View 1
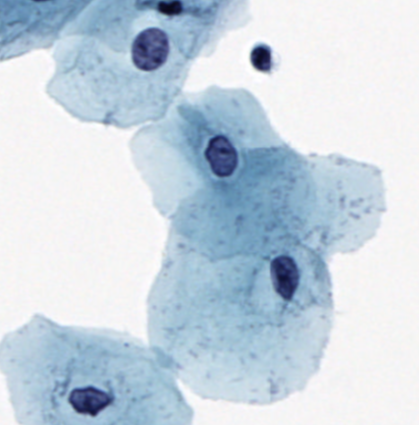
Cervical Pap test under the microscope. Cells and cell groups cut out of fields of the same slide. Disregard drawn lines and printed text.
Intermediate squamous cell(s). Category: normal cellular component.
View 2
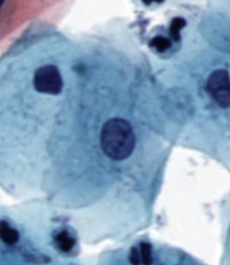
Intermediate squamous cell(s).
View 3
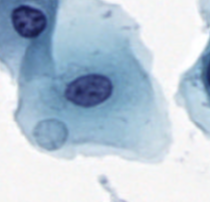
Intermediate squamous cell(s). Category: normal cellular component.
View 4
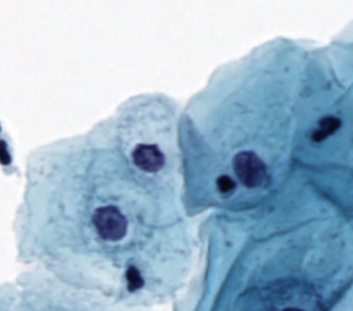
The finding here is intermediate squamous cell(s).